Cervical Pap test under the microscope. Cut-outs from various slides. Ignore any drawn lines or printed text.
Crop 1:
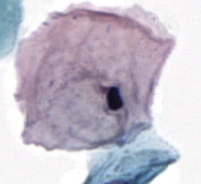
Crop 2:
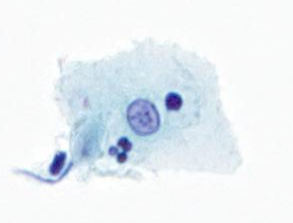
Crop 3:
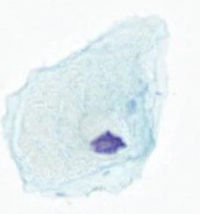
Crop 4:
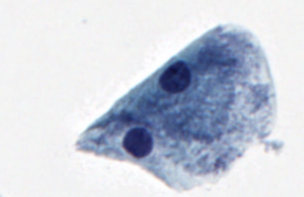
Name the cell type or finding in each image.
Crop 1: superficial squamous cell(s)
Crop 2: Trichomonas vaginalis
Crop 3: superficial squamous cell(s)
Crop 4: intermediate squamous cell(s)